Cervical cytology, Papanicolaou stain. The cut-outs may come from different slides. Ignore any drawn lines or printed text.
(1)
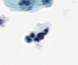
This shows polymorphonuclear neutrophil(s).
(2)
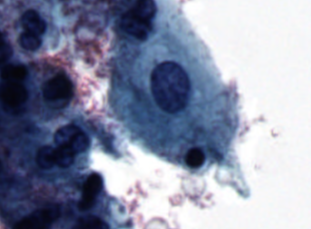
Seen here: Gardnerella vaginalis (category: organism).
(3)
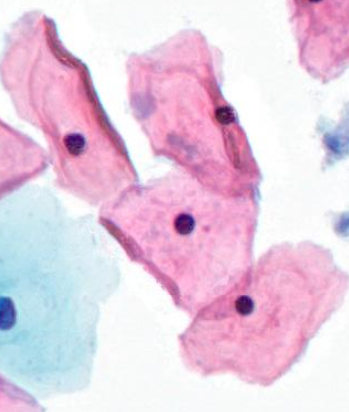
Seen here: superficial squamous cell(s) (category: normal cellular component).
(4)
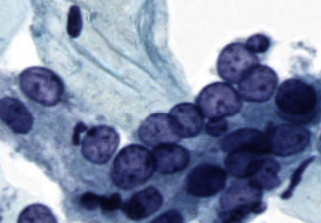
This shows atypical squamous cells, cannot exclude HSIL (ASC-H).
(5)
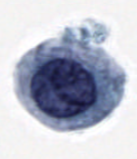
The finding here is atypical squamous cells, cannot exclude HSIL (ASC-H).
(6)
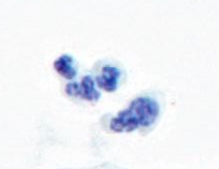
The finding here is polymorphonuclear neutrophil(s).